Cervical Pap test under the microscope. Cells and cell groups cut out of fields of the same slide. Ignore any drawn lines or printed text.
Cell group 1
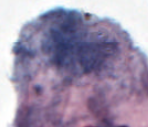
Interpretation: superficial squamous cell(s).
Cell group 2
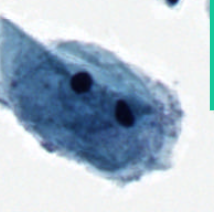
This shows intermediate squamous cell(s).
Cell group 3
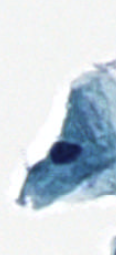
Superficial squamous cell(s).
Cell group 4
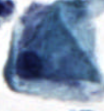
Superficial squamous cell(s).
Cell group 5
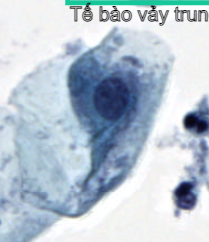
Intermediate squamous cell(s). Category: normal cellular component.
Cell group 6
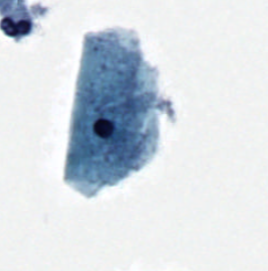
Intermediate squamous cell(s). Category: normal cellular component.
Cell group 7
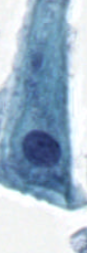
Interpretation: intermediate squamous cell(s).
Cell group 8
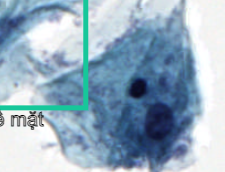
Interpretation: intermediate squamous cell(s).